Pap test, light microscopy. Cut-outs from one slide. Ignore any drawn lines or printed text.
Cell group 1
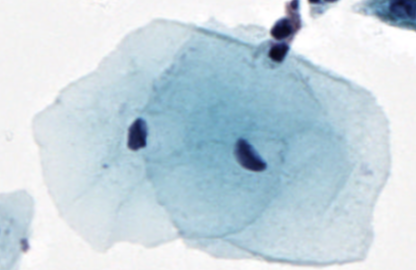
Superficial squamous cell(s). Category: normal cellular component.
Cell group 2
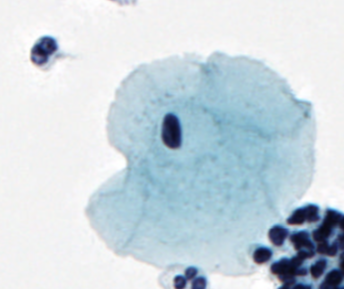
Interpretation: superficial squamous cell(s).
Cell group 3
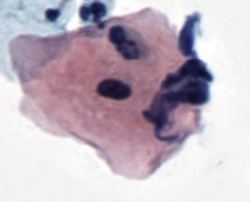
The finding here is superficial squamous cell(s).
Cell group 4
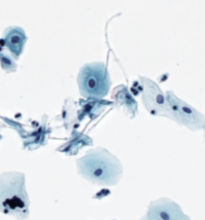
Read as Candida spp.
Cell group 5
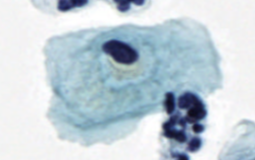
Superficial squamous cell(s). Category: normal cellular component.